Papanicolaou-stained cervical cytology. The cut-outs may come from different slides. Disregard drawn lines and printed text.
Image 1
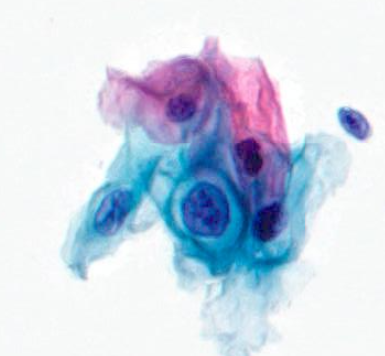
Seen here: LSIL (category: epithelial cell abnormality, squamous).
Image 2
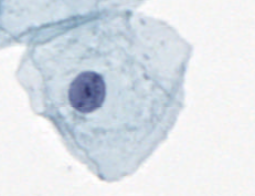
Intermediate squamous cell(s).
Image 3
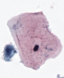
The finding here is superficial squamous cell(s).
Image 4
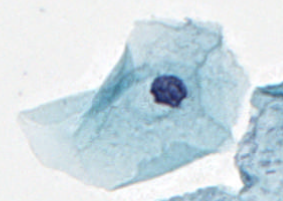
Read as intermediate squamous cell(s).
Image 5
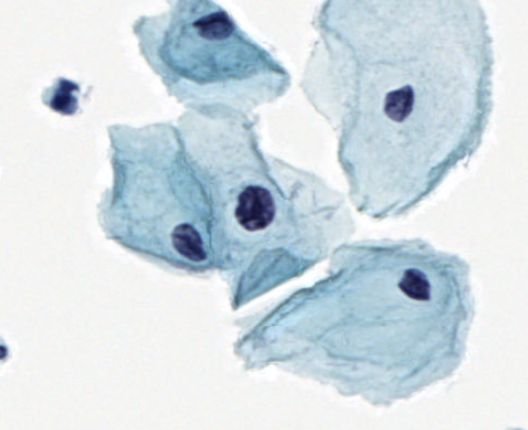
This shows intermediate squamous cell(s).
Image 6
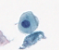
Parabasal cell(s). Category: normal cellular component.
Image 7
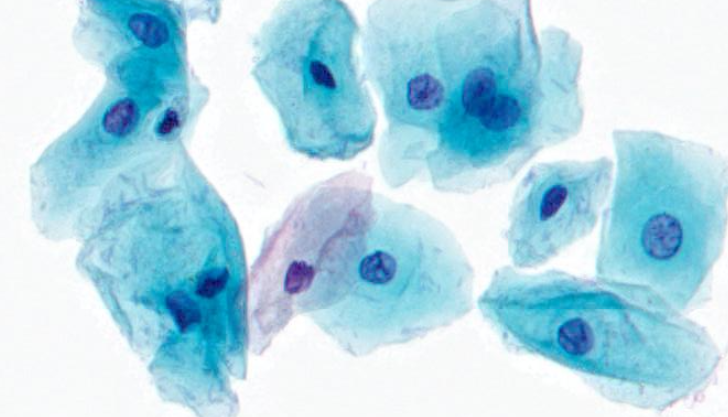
Read as intermediate squamous cell(s).
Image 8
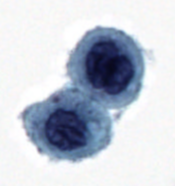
Seen here: HSIL (category: epithelial cell abnormality, squamous).